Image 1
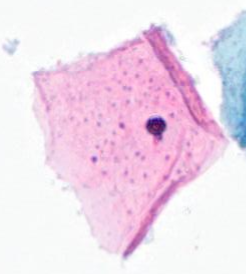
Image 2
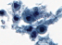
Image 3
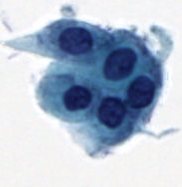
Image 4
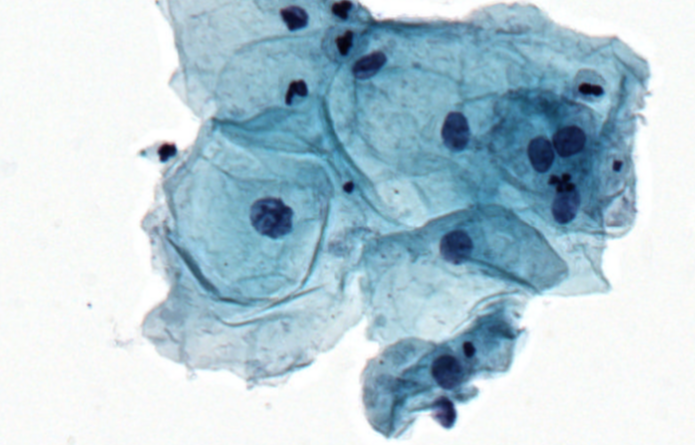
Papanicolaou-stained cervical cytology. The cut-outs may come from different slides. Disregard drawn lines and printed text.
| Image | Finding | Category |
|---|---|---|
| 1 | superficial squamous cell(s) | normal cellular component |
| 2 | parabasal cell(s) | normal cellular component |
| 3 | squamous metaplasia | non-neoplastic finding |
| 4 | intermediate squamous cell(s) | normal cellular component |